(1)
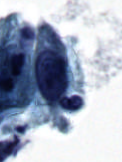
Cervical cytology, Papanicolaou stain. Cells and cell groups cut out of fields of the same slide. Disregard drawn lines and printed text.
High-grade squamous intraepithelial lesion (HSIL). Category: epithelial cell abnormality, squamous.
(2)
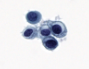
Seen here: high-grade squamous intraepithelial lesion (HSIL) (category: epithelial cell abnormality, squamous).
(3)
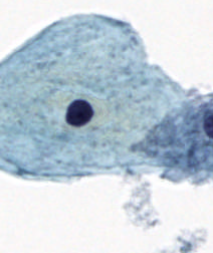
Superficial squamous cell(s). Category: normal cellular component.
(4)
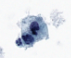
Seen here: atypical squamous cells of undetermined significance (ASC-US) (category: epithelial cell abnormality, squamous).